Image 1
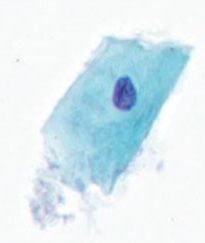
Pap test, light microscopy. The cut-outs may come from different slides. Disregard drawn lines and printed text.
The finding here is intermediate squamous cell(s).
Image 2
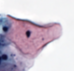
The finding here is superficial squamous cell(s).
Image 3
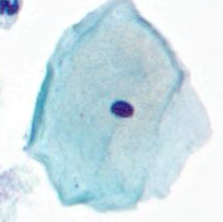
Read as superficial squamous cell(s).
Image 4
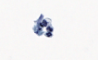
The finding here is neutrophil(s).
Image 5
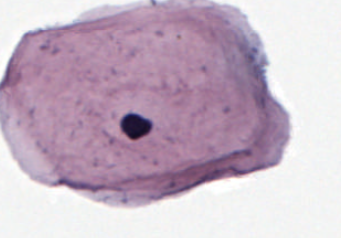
Superficial squamous cell(s). Category: normal cellular component.